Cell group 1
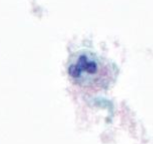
Pap test, light microscopy.
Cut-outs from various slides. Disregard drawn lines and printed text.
{"finding": "neutrophil(s)"}
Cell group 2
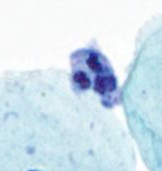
{"finding": "neutrophil(s)"}
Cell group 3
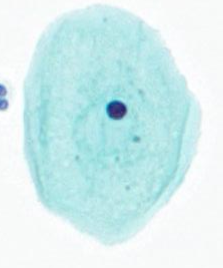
{"finding": "superficial squamous cell(s)", "category": "normal cellular component"}